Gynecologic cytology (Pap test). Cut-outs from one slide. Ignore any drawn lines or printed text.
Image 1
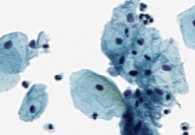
Finding: intermediate squamous cell(s)
Category: normal cellular component
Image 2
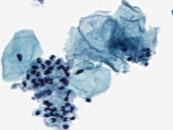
Finding: intermediate squamous cell(s)
Category: normal cellular component
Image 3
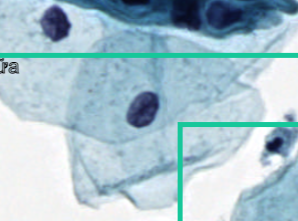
Finding: intermediate squamous cell(s)
Category: normal cellular component
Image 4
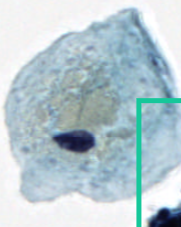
Finding: intermediate squamous cell(s)
Category: normal cellular component
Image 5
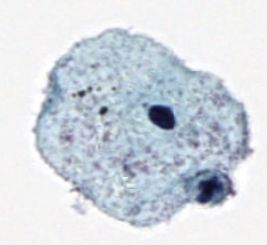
Finding: intermediate squamous cell(s)
Category: normal cellular component
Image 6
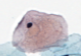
Finding: superficial squamous cell(s)
Category: normal cellular component
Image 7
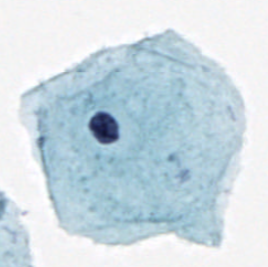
Finding: intermediate squamous cell(s)
Category: normal cellular component
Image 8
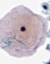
Finding: superficial squamous cell(s)
Category: normal cellular component